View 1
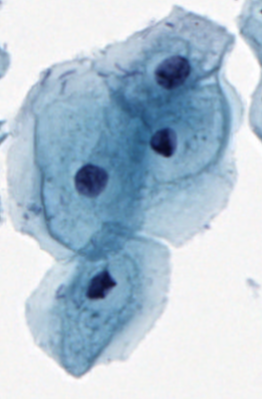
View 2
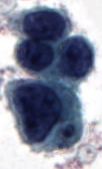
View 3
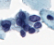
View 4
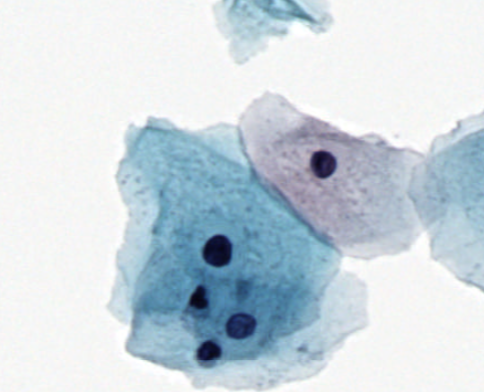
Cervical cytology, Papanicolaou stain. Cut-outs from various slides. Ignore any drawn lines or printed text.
View 1: intermediate squamous cell(s)
View 2: adenocarcinoma, NOS
View 3: high-grade squamous intraepithelial lesion (HSIL)
View 4: superficial squamous cell(s)